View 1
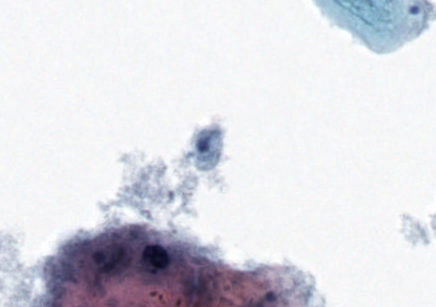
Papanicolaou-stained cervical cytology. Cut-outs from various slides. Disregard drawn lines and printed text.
Finding: Trichomonas vaginalis
Category: organism
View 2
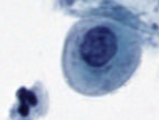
Finding: parabasal cell(s)
Category: normal cellular component
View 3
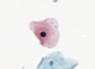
Finding: superficial squamous cell(s)
Category: normal cellular component
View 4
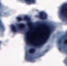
Finding: HSV-infected cell(s)
Category: organism